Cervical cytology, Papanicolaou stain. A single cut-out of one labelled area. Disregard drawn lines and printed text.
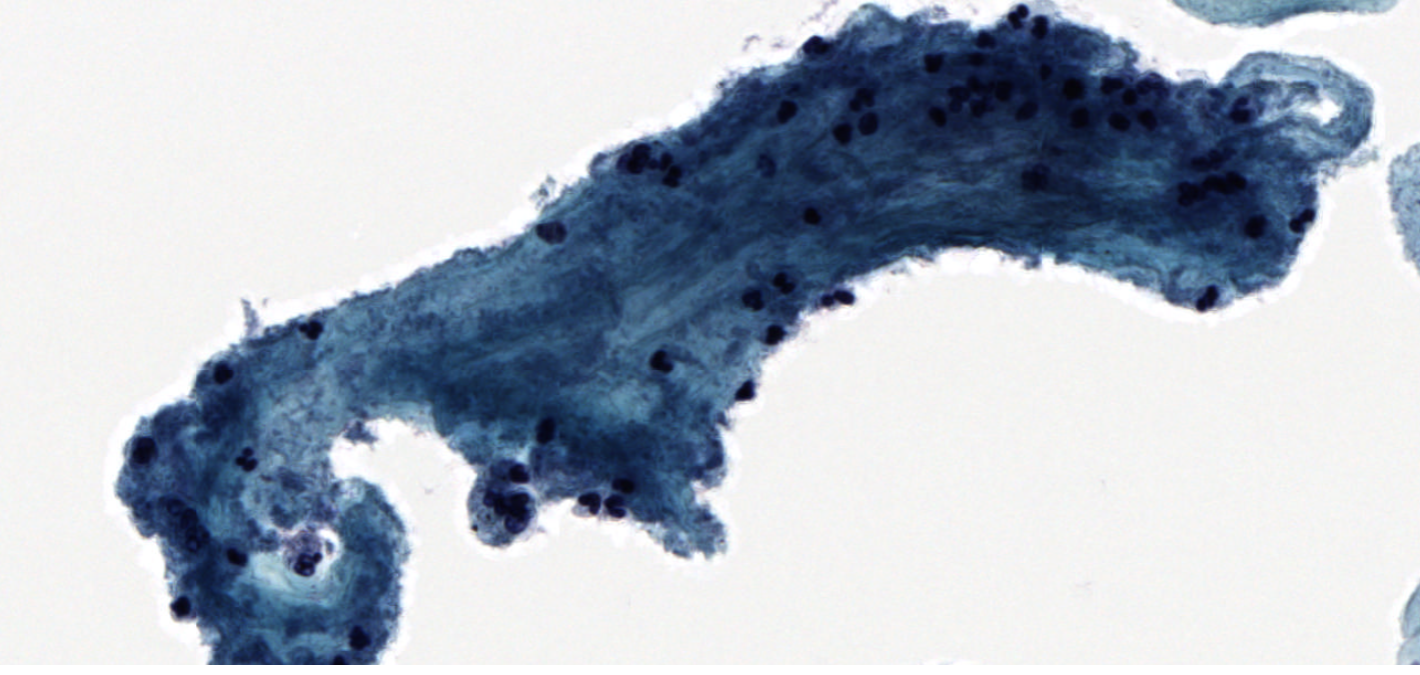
{"finding": "neutrophil(s)"}